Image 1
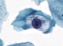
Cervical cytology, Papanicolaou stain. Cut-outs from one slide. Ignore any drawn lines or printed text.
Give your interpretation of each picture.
Interpretation: low-grade squamous intraepithelial lesion (LSIL).
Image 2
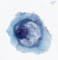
Low-grade squamous intraepithelial lesion (LSIL).
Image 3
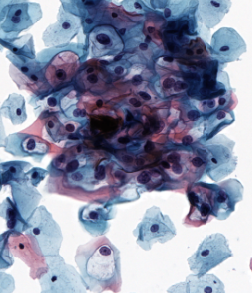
This shows low-grade squamous intraepithelial lesion (LSIL).
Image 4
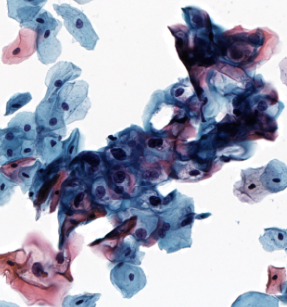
Seen here: low-grade squamous intraepithelial lesion (LSIL) (category: epithelial cell abnormality, squamous).
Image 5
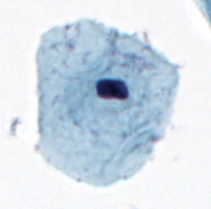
This shows intermediate squamous cell(s).
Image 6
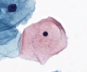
Interpretation: superficial squamous cell(s).
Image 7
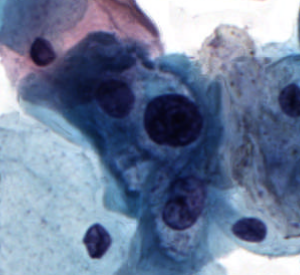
This shows low-grade squamous intraepithelial lesion (LSIL).
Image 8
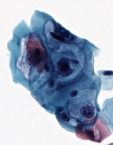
Low-grade squamous intraepithelial lesion (LSIL). Category: epithelial cell abnormality, squamous.